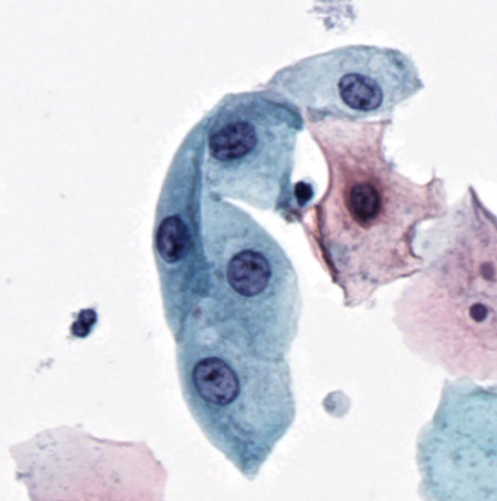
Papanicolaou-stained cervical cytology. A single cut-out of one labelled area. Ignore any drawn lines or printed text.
Finding: squamous metaplasia
Category: non-neoplastic finding